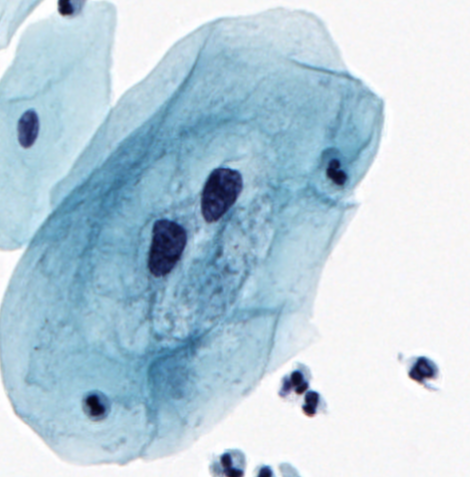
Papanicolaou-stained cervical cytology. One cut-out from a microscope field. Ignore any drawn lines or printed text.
Seen here: ASC-US (category: epithelial cell abnormality, squamous).